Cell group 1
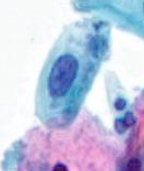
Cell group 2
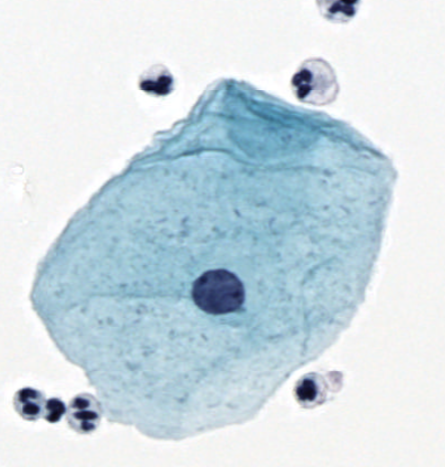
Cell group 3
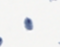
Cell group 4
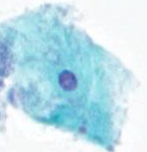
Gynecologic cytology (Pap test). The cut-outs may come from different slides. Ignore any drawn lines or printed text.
Cell group 1: atypical squamous cells, cannot exclude HSIL (ASC-H)
Cell group 2: intermediate squamous cell(s)
Cell group 3: Trichomonas vaginalis
Cell group 4: Gardnerella vaginalis (shift in flora suggestive of bacterial vaginosis)